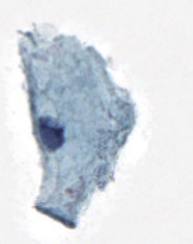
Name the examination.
Cervical Pap test under the microscope.
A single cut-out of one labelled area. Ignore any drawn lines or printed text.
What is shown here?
Intermediate squamous cell(s). Category: normal cellular component.